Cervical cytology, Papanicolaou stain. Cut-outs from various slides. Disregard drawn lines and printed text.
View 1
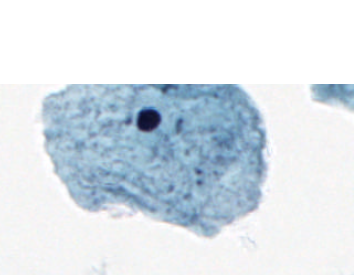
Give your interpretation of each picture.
Read as superficial squamous cell(s).
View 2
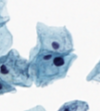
The finding here is atypical squamous cells of undetermined significance (ASC-US).
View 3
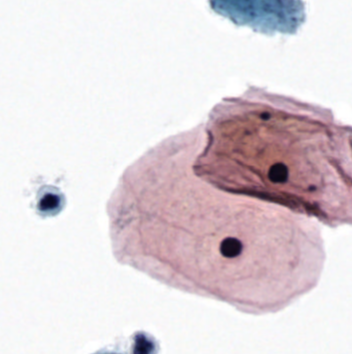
Seen here: superficial squamous cell(s) (category: normal cellular component).
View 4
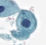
The finding here is squamous metaplasia.
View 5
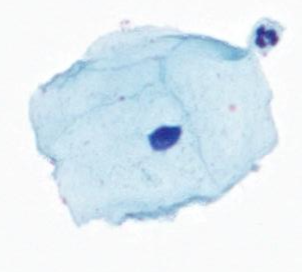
Intermediate squamous cell(s). Category: normal cellular component.
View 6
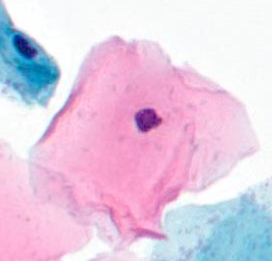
This shows superficial squamous cell(s).
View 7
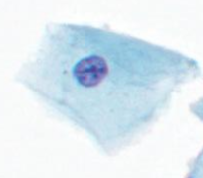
Intermediate squamous cell(s).
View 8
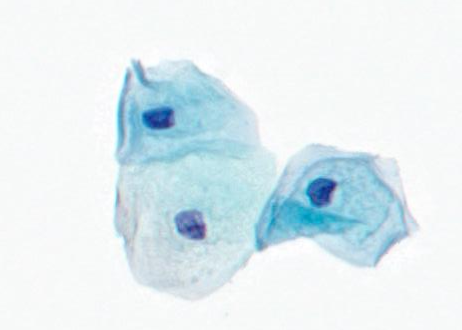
Seen here: intermediate squamous cell(s) (category: normal cellular component).